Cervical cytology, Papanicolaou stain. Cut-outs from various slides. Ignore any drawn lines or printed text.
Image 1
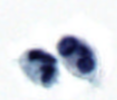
Finding: neutrophil(s)
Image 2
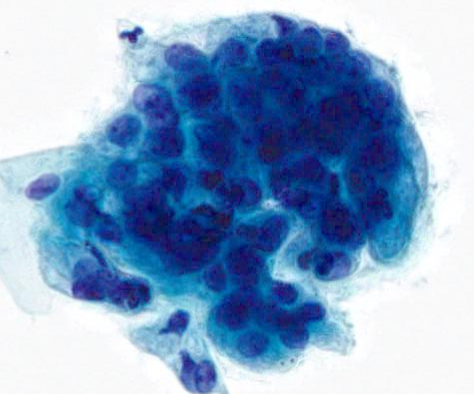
Finding: endocervical glandular cell(s)
Category: normal cellular component
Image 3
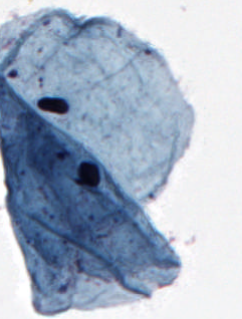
Finding: intermediate squamous cell(s)
Category: normal cellular component
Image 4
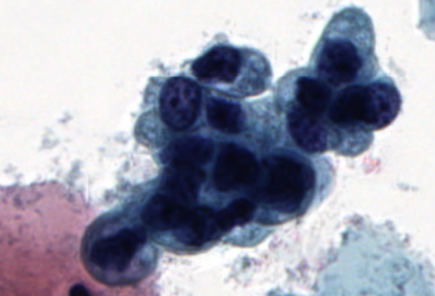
Finding: atypical endocervical cells, favor neoplastic
Category: epithelial cell abnormality, glandular
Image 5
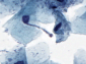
Finding: fungal organisms morphologically consistent with Candida spp.
Category: organism